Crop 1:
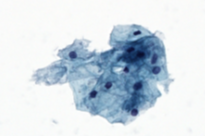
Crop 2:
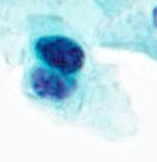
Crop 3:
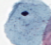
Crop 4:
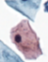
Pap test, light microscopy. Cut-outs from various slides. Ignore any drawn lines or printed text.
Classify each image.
Crop 1: shift in flora suggestive of bacterial vaginosis
Crop 2: ASC-H
Crop 3: superficial squamous cell(s)
Crop 4: superficial squamous cell(s)